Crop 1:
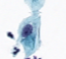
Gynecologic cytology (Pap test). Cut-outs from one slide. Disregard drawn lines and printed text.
The finding here is squamous cell(s) with repair.
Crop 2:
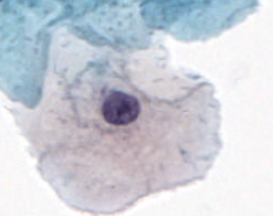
Seen here: intermediate squamous cell(s) (category: normal cellular component).
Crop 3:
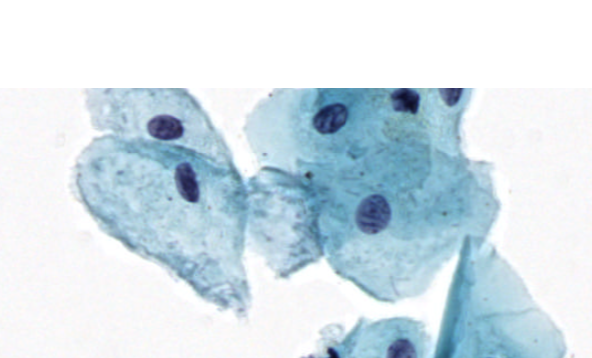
Intermediate squamous cell(s). Category: normal cellular component.
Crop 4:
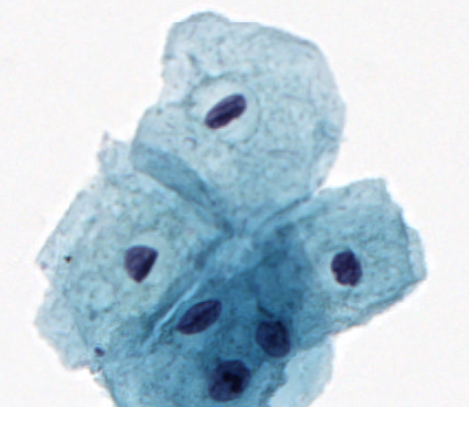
This shows intermediate squamous cell(s).